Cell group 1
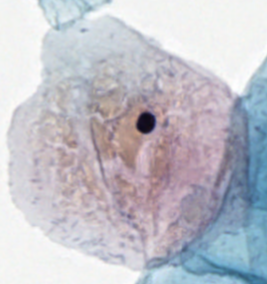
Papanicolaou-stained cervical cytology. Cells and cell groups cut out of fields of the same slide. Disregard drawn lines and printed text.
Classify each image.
Superficial squamous cell(s).
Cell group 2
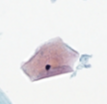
Seen here: superficial squamous cell(s) (category: normal cellular component).
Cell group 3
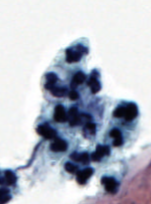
This shows neutrophil(s).
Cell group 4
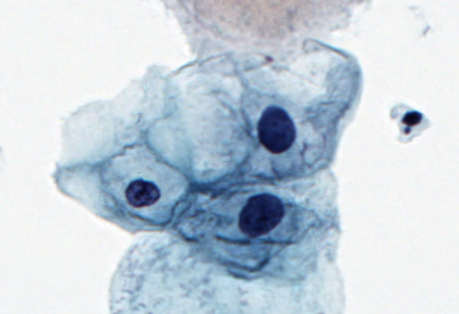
Interpretation: intermediate squamous cell(s).
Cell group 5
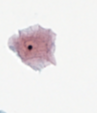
Superficial squamous cell(s). Category: normal cellular component.